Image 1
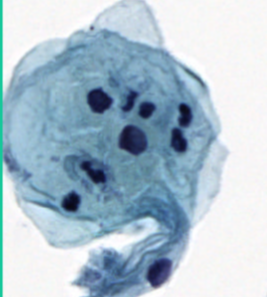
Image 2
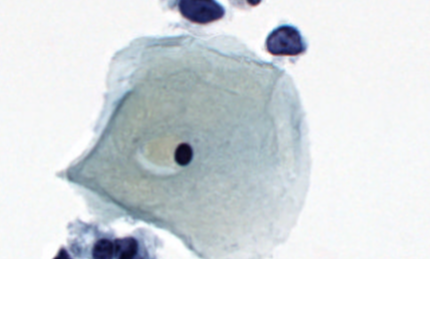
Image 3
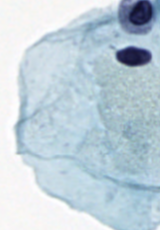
Papanicolaou-stained cervical cytology.
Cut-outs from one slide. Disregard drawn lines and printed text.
Image 1: intermediate squamous cell(s)
Image 2: superficial squamous cell(s)
Image 3: intermediate squamous cell(s)